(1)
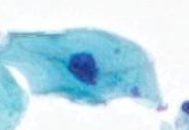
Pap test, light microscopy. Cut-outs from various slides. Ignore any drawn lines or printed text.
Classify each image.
Superficial squamous cell(s). Category: normal cellular component.
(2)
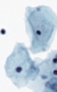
Seen here: intermediate squamous cell(s) (category: normal cellular component).
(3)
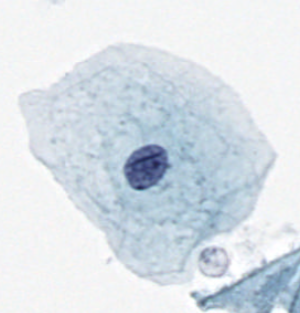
Intermediate squamous cell(s). Category: normal cellular component.
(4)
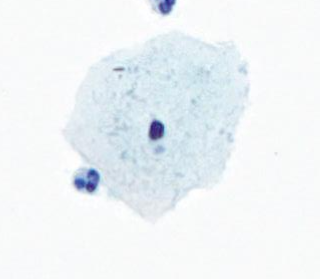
Seen here: superficial squamous cell(s) (category: normal cellular component).